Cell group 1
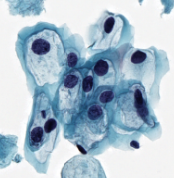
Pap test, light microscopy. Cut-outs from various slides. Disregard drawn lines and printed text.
LSIL. Category: epithelial cell abnormality, squamous.
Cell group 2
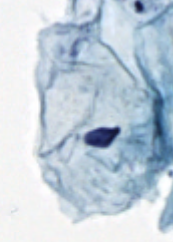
Read as intermediate squamous cell(s).
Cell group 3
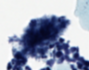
Read as Actinomyces spp.
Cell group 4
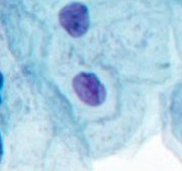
Read as intermediate squamous cell(s).
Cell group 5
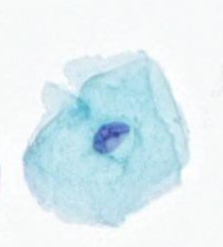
Intermediate squamous cell(s). Category: normal cellular component.